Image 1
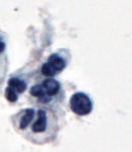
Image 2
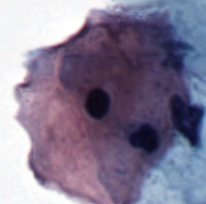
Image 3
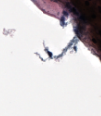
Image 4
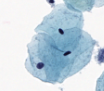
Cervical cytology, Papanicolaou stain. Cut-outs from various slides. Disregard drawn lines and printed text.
Image 1: neutrophil(s)
Image 2: superficial squamous cell(s)
Image 3: Candida spp.
Image 4: superficial squamous cell(s)